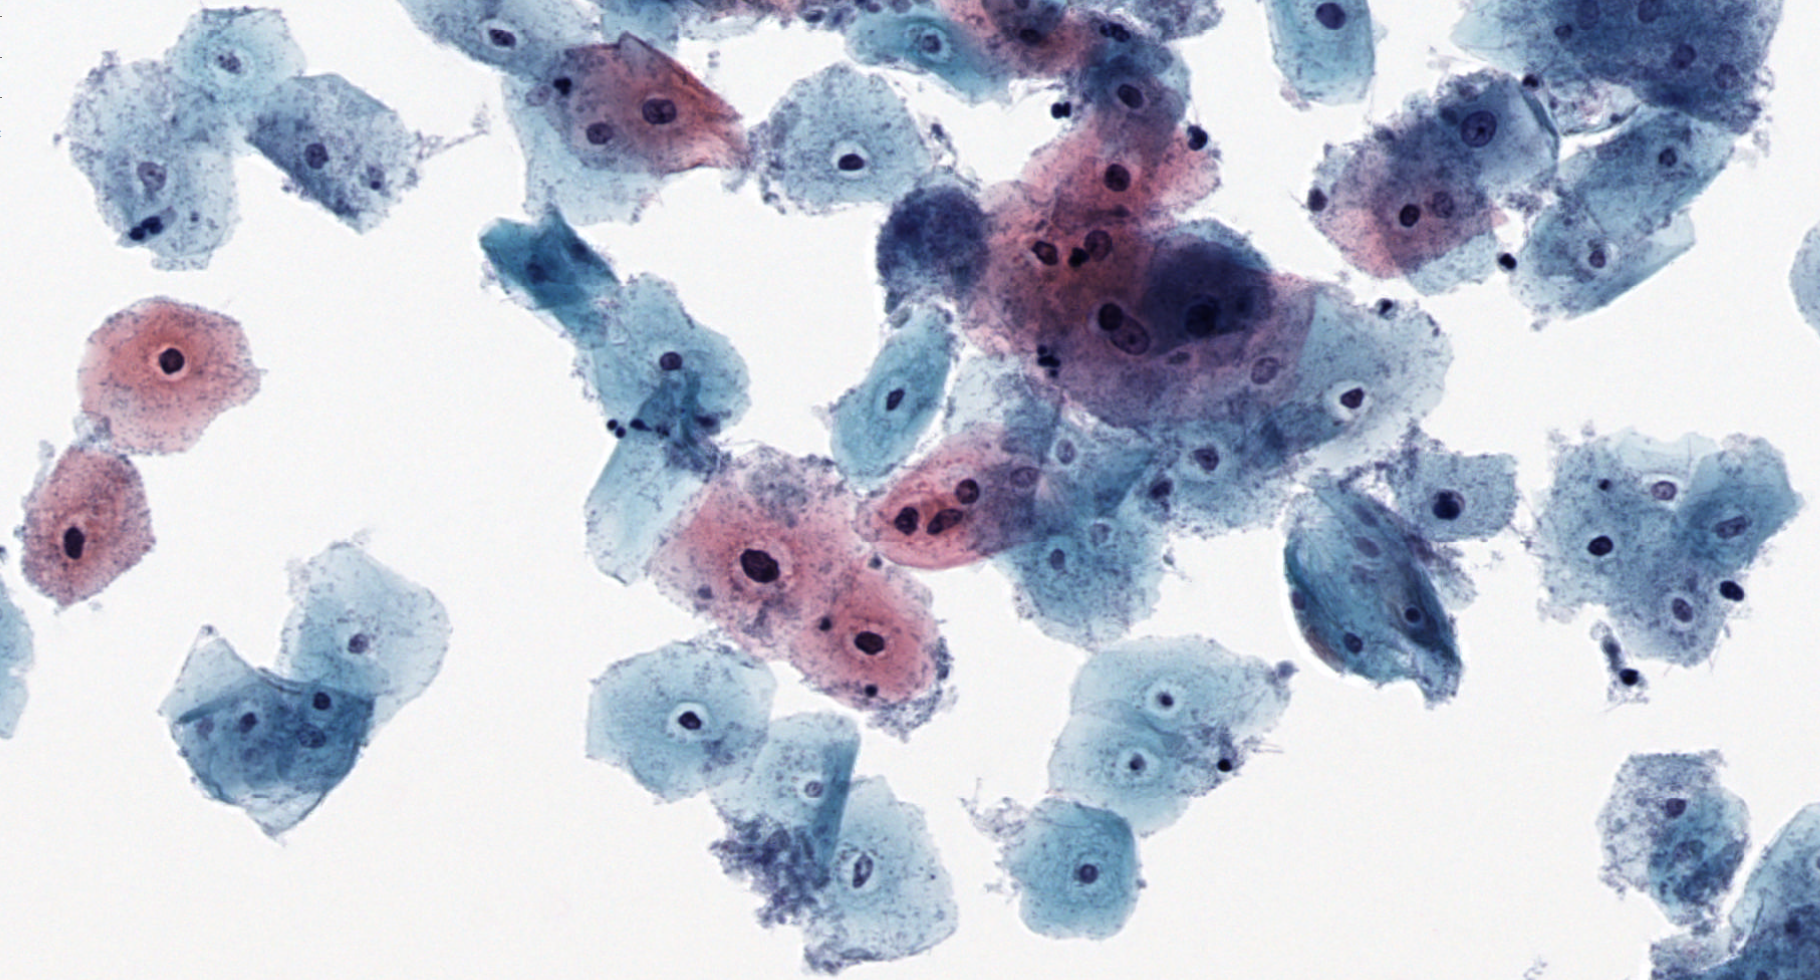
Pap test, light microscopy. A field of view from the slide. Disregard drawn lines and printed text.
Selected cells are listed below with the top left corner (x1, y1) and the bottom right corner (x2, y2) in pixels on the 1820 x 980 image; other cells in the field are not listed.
1. Squamous cell(s) with a perinuclear halo: x1=716, y1=40, x2=978, y2=268
2. Squamous cell(s) with a perinuclear halo: x1=999, y1=598, x2=1338, y2=848